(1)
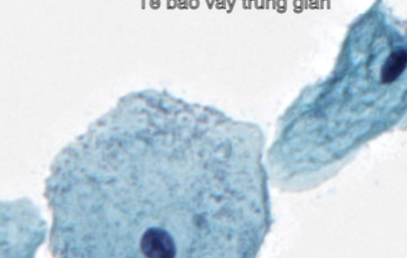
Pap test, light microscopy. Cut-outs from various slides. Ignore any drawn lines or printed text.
Finding: intermediate squamous cell(s)
Category: normal cellular component
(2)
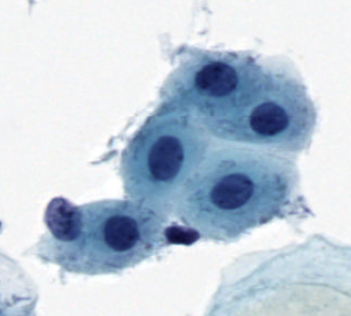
Finding: squamous metaplasia
Category: non-neoplastic finding
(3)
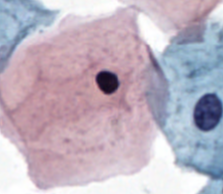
Finding: superficial squamous cell(s)
Category: normal cellular component
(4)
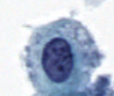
Finding: ASC-H
Category: epithelial cell abnormality, squamous
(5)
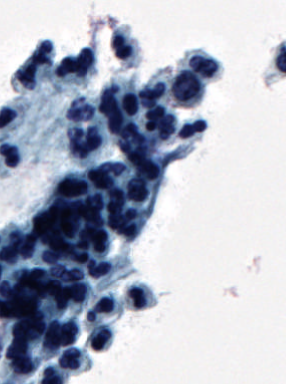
Finding: neutrophil(s)
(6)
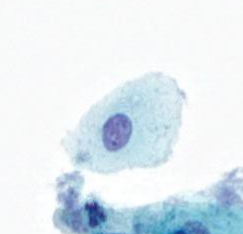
Finding: intermediate squamous cell(s)
Category: normal cellular component
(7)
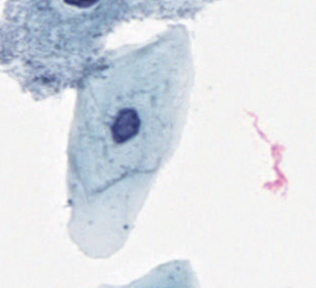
Finding: intermediate squamous cell(s)
Category: normal cellular component
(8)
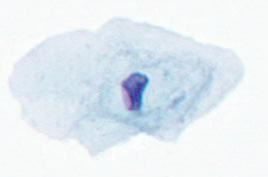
Finding: intermediate squamous cell(s)
Category: normal cellular component